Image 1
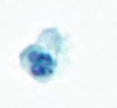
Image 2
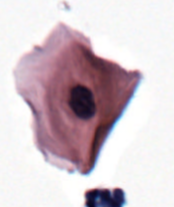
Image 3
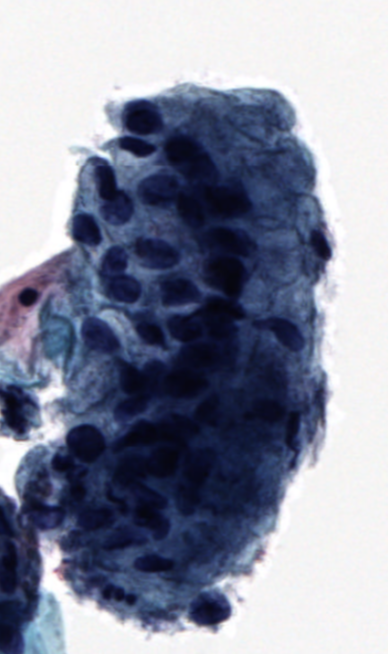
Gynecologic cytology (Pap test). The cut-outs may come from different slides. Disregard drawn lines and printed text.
Image 1: polymorphonuclear neutrophil(s)
Image 2: superficial squamous cell(s)
Image 3: endocervical cell(s)